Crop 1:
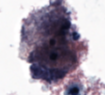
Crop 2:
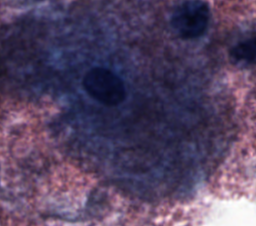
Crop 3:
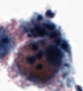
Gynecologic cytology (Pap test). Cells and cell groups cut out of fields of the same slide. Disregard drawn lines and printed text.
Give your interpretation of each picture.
Crop 1: Gardnerella vaginalis (shift in flora suggestive of bacterial vaginosis)
Crop 2: Gardnerella vaginalis (shift in flora suggestive of bacterial vaginosis)
Crop 3: Gardnerella vaginalis (shift in flora suggestive of bacterial vaginosis)